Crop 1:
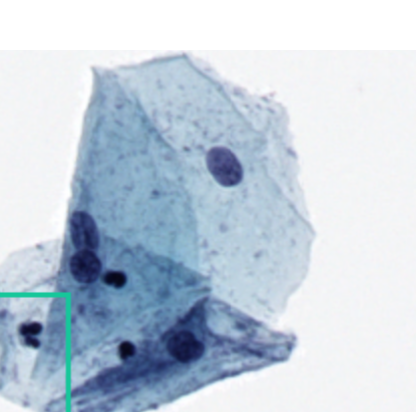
Pap test, light microscopy.
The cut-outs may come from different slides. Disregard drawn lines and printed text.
{"finding": "intermediate squamous cell(s)", "category": "normal cellular component"}
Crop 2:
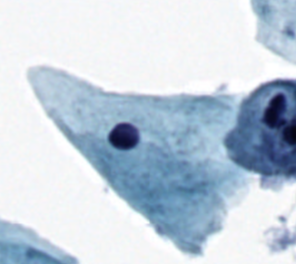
{"finding": "intermediate squamous cell(s)", "category": "normal cellular component"}
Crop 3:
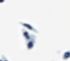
{"finding": "endocervical cell(s)", "category": "normal cellular component"}
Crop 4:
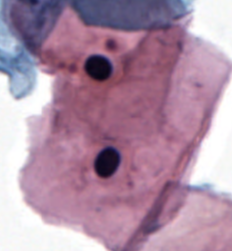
{"finding": "superficial squamous cell(s)", "category": "normal cellular component"}
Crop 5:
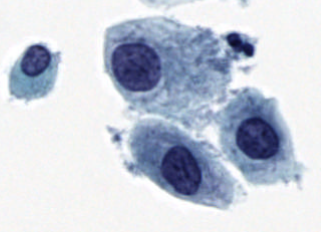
{"finding": "ASC-H", "category": "epithelial cell abnormality, squamous"}